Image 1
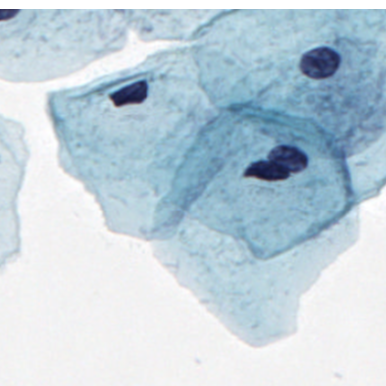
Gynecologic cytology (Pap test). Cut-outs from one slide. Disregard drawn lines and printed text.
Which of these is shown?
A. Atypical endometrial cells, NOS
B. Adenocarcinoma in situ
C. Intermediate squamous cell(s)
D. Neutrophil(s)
C. Intermediate squamous cell(s)
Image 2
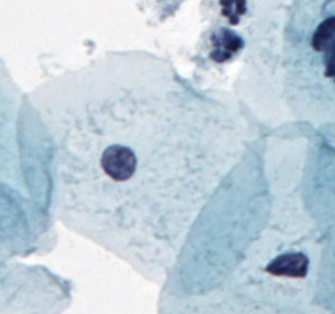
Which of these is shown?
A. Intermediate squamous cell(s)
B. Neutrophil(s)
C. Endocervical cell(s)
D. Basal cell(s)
A. Intermediate squamous cell(s)
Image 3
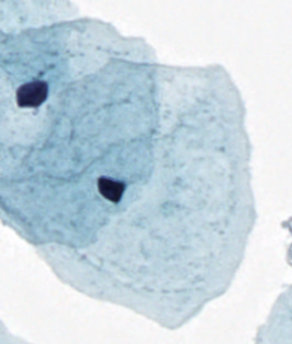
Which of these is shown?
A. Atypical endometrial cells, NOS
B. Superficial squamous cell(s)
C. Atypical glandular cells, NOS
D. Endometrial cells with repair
B. Superficial squamous cell(s)